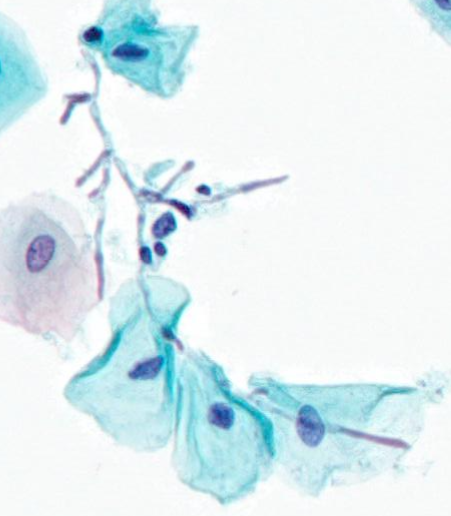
Papanicolaou-stained cervical cytology.
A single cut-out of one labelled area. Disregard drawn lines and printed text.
Finding: fungal organisms morphologically consistent with Candida spp.
Category: organism